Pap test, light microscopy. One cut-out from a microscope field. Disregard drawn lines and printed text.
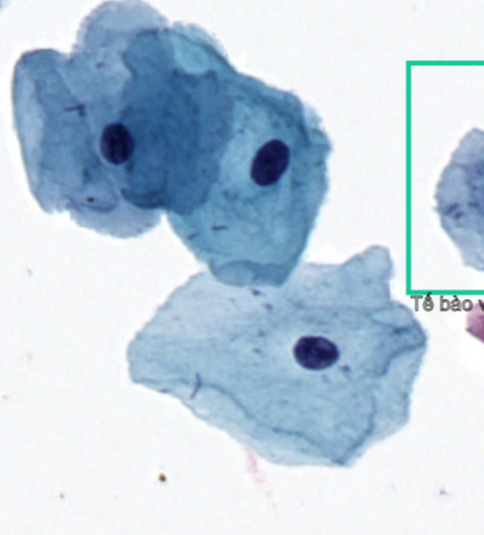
Read as intermediate squamous cell(s).